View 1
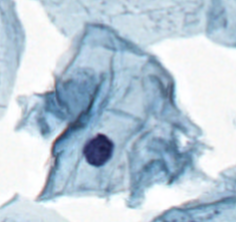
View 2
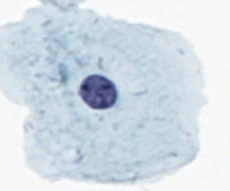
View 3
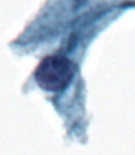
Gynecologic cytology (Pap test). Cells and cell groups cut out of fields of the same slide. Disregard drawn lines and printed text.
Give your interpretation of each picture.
View 1: intermediate squamous cell(s)
View 2: intermediate squamous cell(s)
View 3: intermediate squamous cell(s)